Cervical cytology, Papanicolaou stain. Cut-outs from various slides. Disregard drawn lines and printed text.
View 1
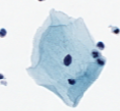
Finding: intermediate squamous cell(s)
Category: normal cellular component
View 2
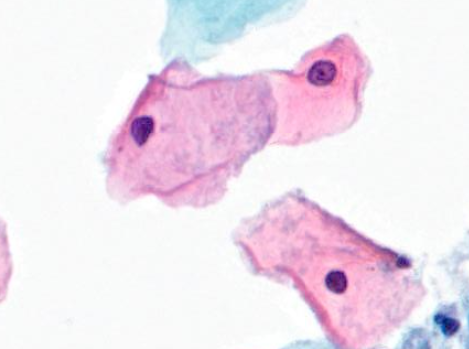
Finding: superficial squamous cell(s)
Category: normal cellular component
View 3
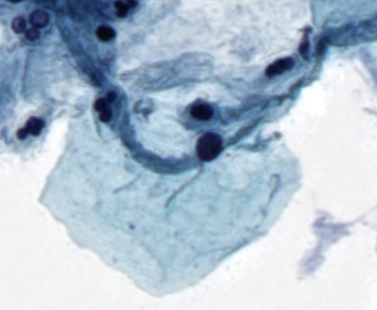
Finding: superficial squamous cell(s)
Category: normal cellular component
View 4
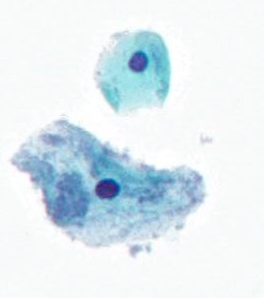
Finding: Gardnerella vaginalis (shift in flora suggestive of bacterial vaginosis)
Category: organism